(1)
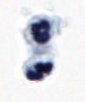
Pap test, light microscopy.
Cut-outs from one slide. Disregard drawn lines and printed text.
{"finding": "neutrophil(s)"}
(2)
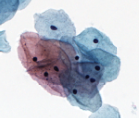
{"finding": "superficial squamous cell(s)", "category": "normal cellular component"}
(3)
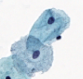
{"finding": "intermediate squamous cell(s)", "category": "normal cellular component"}
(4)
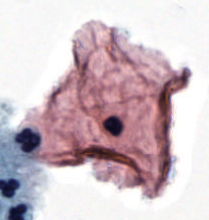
{"finding": "superficial squamous cell(s)", "category": "normal cellular component"}
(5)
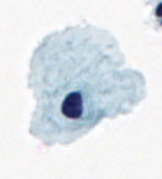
{"finding": "intermediate squamous cell(s)", "category": "normal cellular component"}